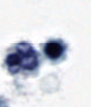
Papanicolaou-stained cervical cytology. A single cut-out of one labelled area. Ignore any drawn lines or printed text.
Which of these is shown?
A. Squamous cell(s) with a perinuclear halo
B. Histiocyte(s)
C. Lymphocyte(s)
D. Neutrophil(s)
D. Neutrophil(s)